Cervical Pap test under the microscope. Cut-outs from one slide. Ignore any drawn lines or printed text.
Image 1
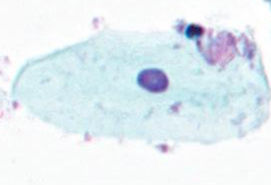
{"finding": "intermediate squamous cell(s)", "category": "normal cellular component"}
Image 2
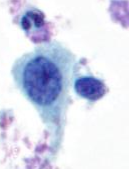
{"finding": "ASC-H", "category": "epithelial cell abnormality, squamous"}
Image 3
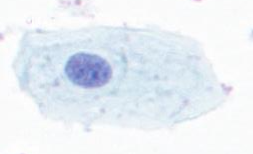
{"finding": "intermediate squamous cell(s)", "category": "normal cellular component"}
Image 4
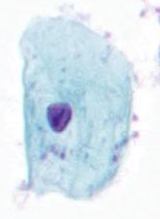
{"finding": "intermediate squamous cell(s)", "category": "normal cellular component"}
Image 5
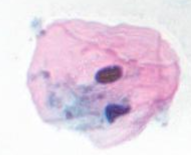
{"finding": "superficial squamous cell(s)", "category": "normal cellular component"}